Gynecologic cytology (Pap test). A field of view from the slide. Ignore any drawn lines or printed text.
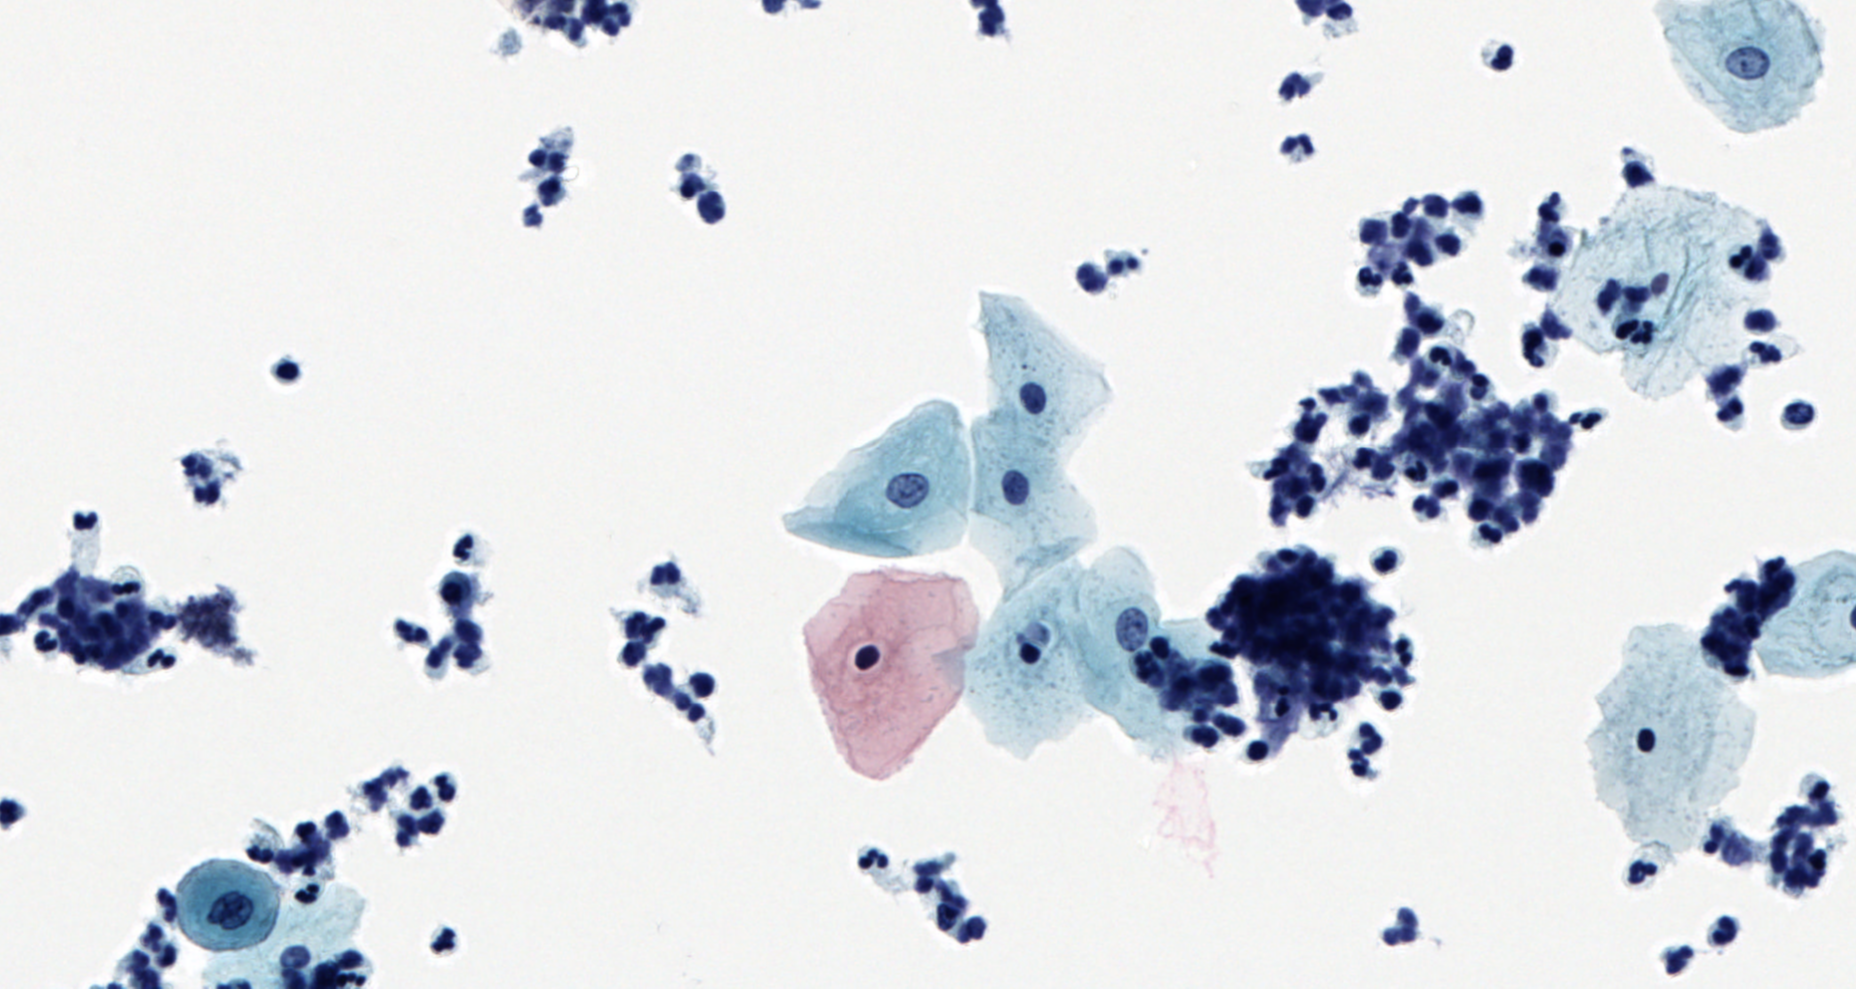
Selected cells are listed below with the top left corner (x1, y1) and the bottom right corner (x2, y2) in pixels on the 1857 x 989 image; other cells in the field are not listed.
1. Parabasal cell(s): x1=144, y1=821, x2=301, y2=969
2. Polymorphonuclear neutrophil(s): x1=364, y1=753, x2=465, y2=860
3. Polymorphonuclear neutrophil(s): x1=445, y1=531, x2=491, y2=563
4. Polymorphonuclear neutrophil(s): x1=515, y1=136, x2=576, y2=232
5. Polymorphonuclear neutrophil(s): x1=606, y1=537, x2=735, y2=755
6. Polymorphonuclear neutrophil(s): x1=643, y1=149, x2=764, y2=266
7. Intermediate squamous cell(s): x1=779, y1=260, x2=1111, y2=570
8. Superficial squamous cell(s): x1=796, y1=572, x2=986, y2=779
9. Polymorphonuclear neutrophil(s): x1=912, y1=856, x2=991, y2=965
10. Polymorphonuclear neutrophil(s): x1=1270, y1=64, x2=1329, y2=179
11. Polymorphonuclear neutrophil(s): x1=1320, y1=703, x2=1409, y2=810
12. Polymorphonuclear neutrophil(s): x1=1460, y1=29, x2=1543, y2=98
13. Superficial squamous cell(s): x1=1567, y1=592, x2=1772, y2=862
14. Polymorphonuclear neutrophil(s): x1=1632, y1=877, x2=1761, y2=989
15. Intermediate squamous cell(s): x1=1660, y1=0, x2=1824, y2=160